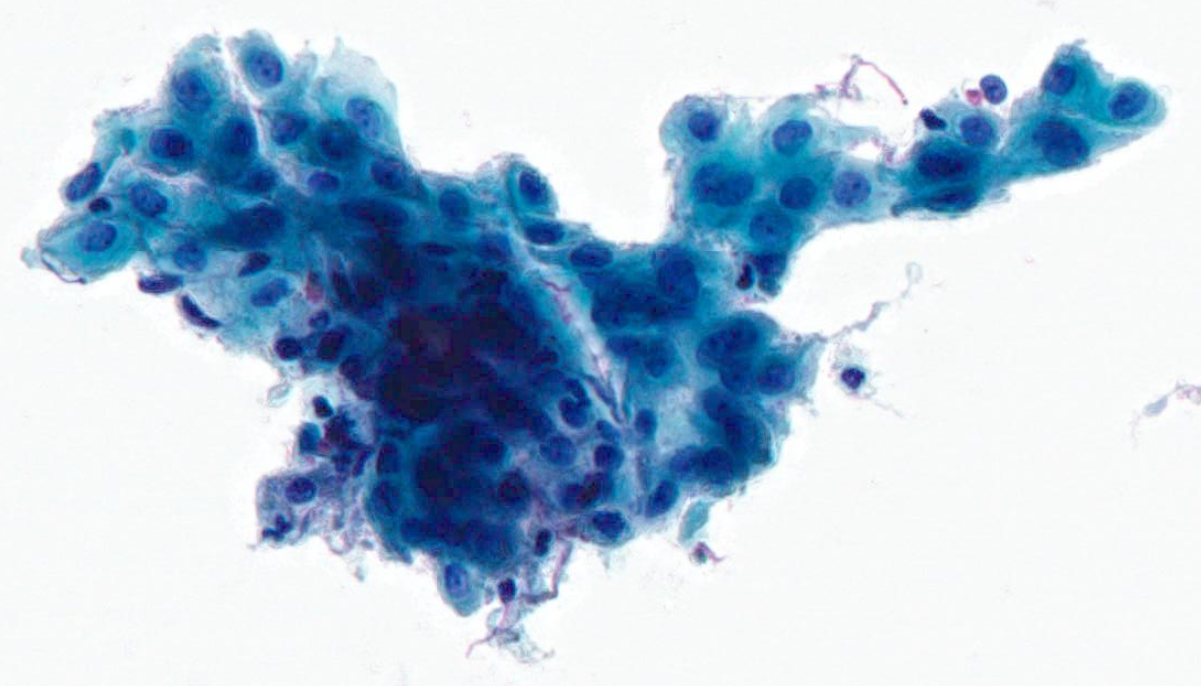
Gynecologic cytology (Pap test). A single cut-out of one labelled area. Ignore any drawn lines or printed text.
Read as squamous metaplasia.